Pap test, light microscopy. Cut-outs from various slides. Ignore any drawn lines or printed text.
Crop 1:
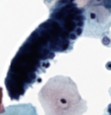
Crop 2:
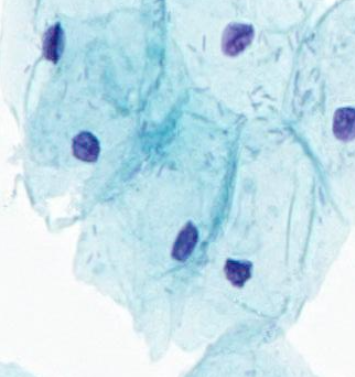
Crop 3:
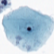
Crop 1: endocervical cell(s)
Crop 2: superficial squamous cell(s)
Crop 3: superficial squamous cell(s)